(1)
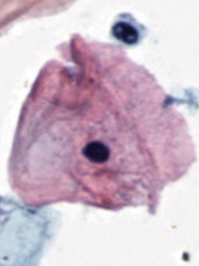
Pap test, light microscopy.
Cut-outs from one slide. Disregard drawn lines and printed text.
{"finding": "superficial squamous cell(s)", "category": "normal cellular component"}
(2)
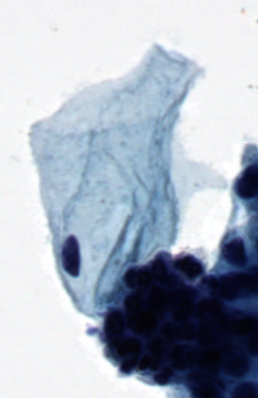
{"finding": "superficial squamous cell(s)", "category": "normal cellular component"}
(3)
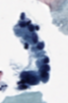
{"finding": "endocervical cell(s)", "category": "normal cellular component"}
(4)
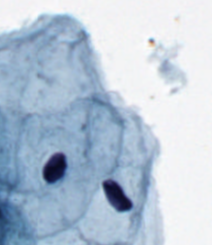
{"finding": "superficial squamous cell(s)", "category": "normal cellular component"}
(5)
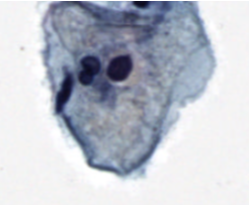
{"finding": "superficial squamous cell(s)", "category": "normal cellular component"}